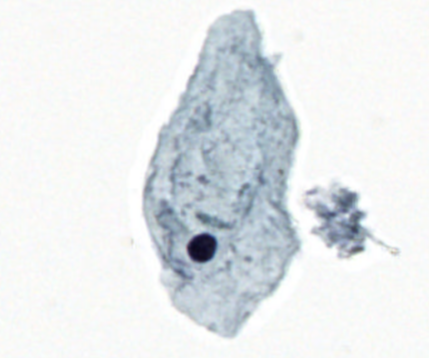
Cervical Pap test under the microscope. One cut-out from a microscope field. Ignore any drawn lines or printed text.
Finding: superficial squamous cell(s)
Category: normal cellular component